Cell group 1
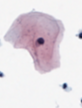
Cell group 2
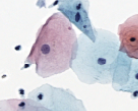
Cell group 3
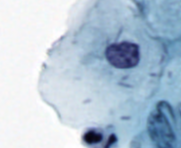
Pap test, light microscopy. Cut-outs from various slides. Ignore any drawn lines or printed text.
Cell group 1: superficial squamous cell(s)
Cell group 2: superficial squamous cell(s)
Cell group 3: intermediate squamous cell(s)